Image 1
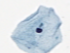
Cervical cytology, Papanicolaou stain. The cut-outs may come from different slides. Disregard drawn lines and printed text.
Read as superficial squamous cell(s).
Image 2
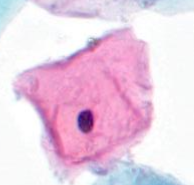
Superficial squamous cell(s).
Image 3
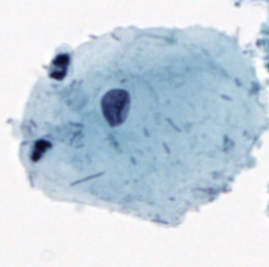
Read as intermediate squamous cell(s).